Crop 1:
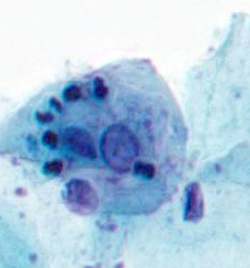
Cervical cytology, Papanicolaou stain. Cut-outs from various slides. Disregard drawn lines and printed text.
The finding here is low-grade squamous intraepithelial lesion (LSIL).
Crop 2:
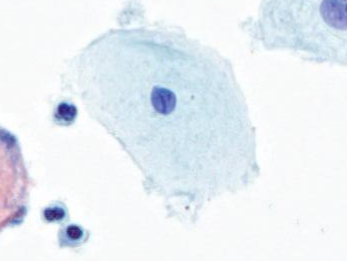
Intermediate squamous cell(s). Category: normal cellular component.
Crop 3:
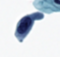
Interpretation: HSIL.
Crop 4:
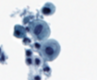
Interpretation: squamous metaplasia.